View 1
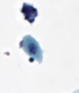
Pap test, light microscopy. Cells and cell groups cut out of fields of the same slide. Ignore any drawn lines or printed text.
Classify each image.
Squamous metaplasia.
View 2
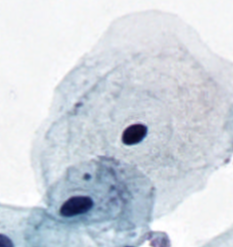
Superficial squamous cell(s). Category: normal cellular component.
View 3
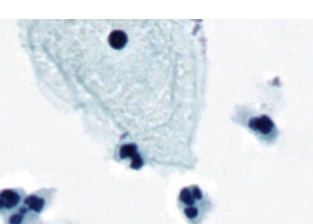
The finding here is superficial squamous cell(s).
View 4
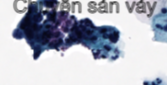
The finding here is squamous metaplasia.
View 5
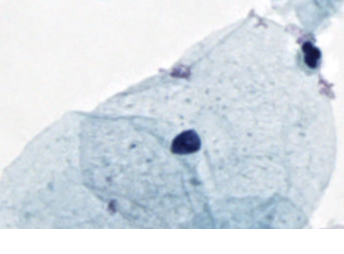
Seen here: superficial squamous cell(s) (category: normal cellular component).